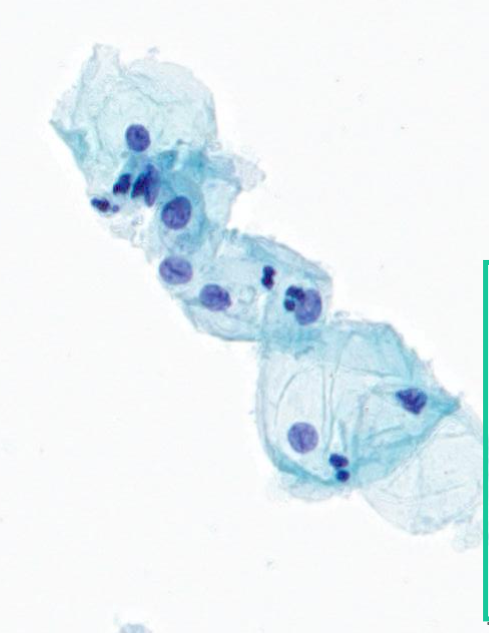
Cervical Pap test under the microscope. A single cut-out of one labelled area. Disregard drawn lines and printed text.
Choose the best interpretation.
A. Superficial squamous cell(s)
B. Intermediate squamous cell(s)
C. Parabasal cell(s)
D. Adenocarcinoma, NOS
B. Intermediate squamous cell(s)